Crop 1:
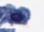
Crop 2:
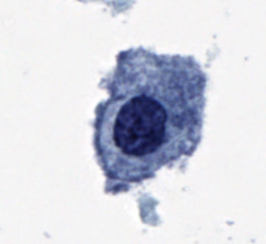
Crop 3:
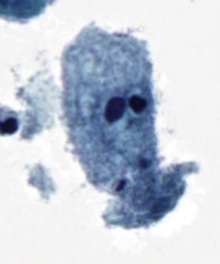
Cervical Pap test under the microscope.
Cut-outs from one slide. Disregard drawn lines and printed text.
Crop 1: low-grade squamous intraepithelial lesion (LSIL)
Crop 2: low-grade squamous intraepithelial lesion (LSIL)
Crop 3: intermediate squamous cell(s)